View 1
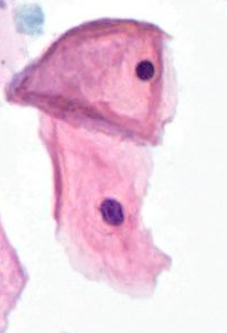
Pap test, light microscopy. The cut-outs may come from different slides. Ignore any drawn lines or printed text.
Seen here: superficial squamous cell(s) (category: normal cellular component).
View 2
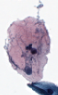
This shows superficial squamous cell(s).
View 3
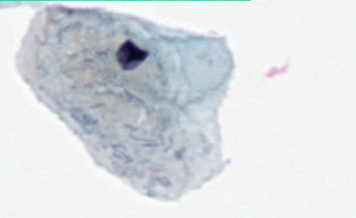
This shows superficial squamous cell(s).
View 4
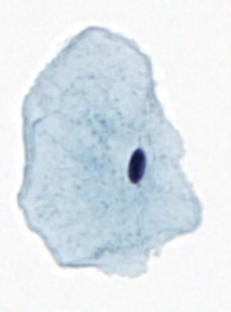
This shows superficial squamous cell(s).
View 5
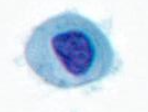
Seen here: atypical squamous cells, cannot exclude HSIL (ASC-H) (category: epithelial cell abnormality, squamous).
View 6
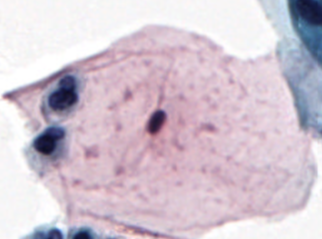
Superficial squamous cell(s).